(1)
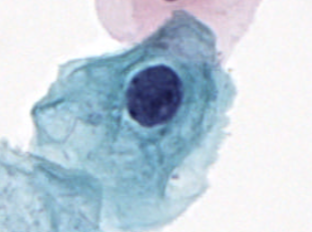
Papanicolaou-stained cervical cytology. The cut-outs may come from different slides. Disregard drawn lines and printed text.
{"finding": "LSIL", "category": "epithelial cell abnormality, squamous"}
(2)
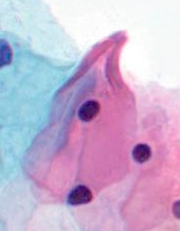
{"finding": "superficial squamous cell(s)", "category": "normal cellular component"}
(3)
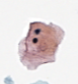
{"finding": "superficial squamous cell(s)", "category": "normal cellular component"}
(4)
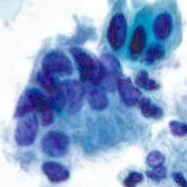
{"finding": "ASC-H", "category": "epithelial cell abnormality, squamous"}
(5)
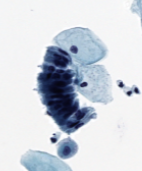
{"finding": "endocervical cell(s)", "category": "normal cellular component"}
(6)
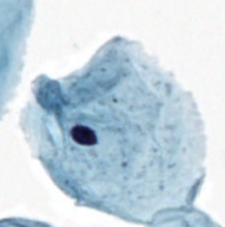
{"finding": "intermediate squamous cell(s)", "category": "normal cellular component"}